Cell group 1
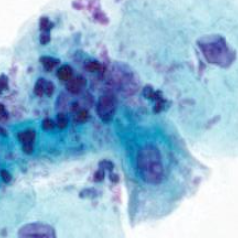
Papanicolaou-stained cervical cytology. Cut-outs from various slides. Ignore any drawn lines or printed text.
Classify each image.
Seen here: Gardnerella vaginalis (shift in flora suggestive of bacterial vaginosis) (category: organism).
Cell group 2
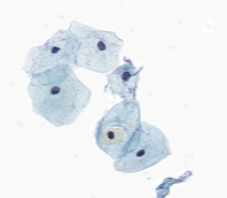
This shows intermediate squamous cell(s).
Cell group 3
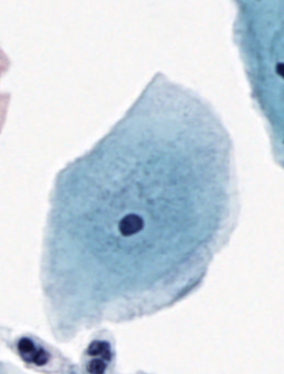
Interpretation: superficial squamous cell(s).
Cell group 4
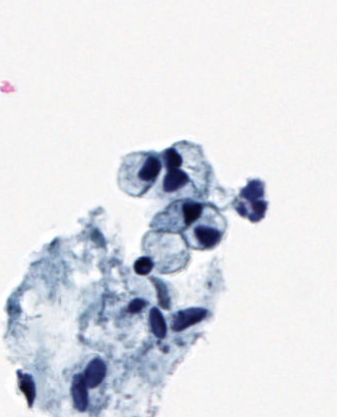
Read as endocervical cell(s).
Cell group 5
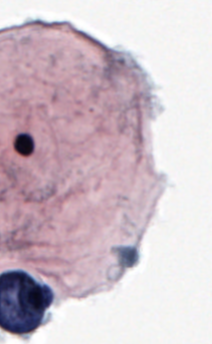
The finding here is superficial squamous cell(s).
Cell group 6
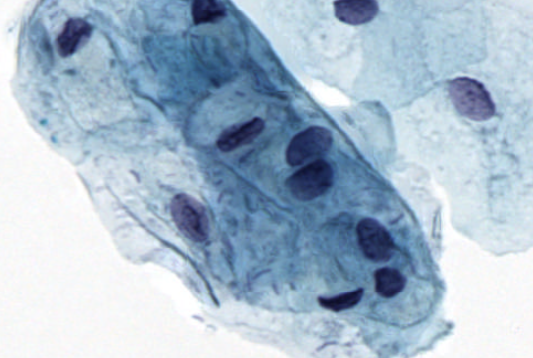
The finding here is ASC-US.
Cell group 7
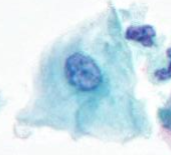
This shows intermediate squamous cell(s).
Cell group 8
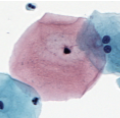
This shows superficial squamous cell(s).